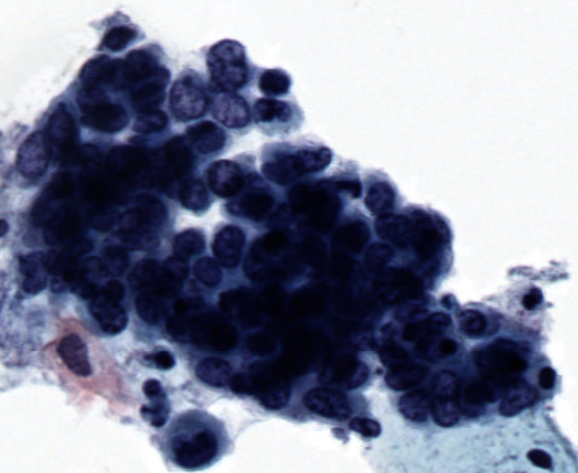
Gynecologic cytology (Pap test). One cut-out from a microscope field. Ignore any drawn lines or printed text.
Read as HSIL.